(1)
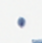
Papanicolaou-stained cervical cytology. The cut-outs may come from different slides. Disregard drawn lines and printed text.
Read as Trichomonas vaginalis.
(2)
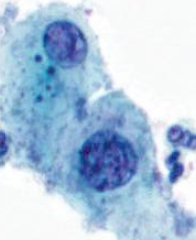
This shows LSIL.
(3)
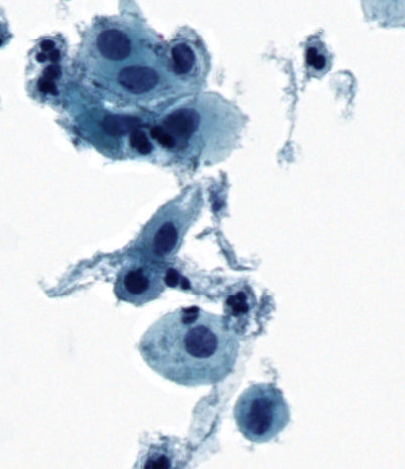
Interpretation: parabasal cell(s).